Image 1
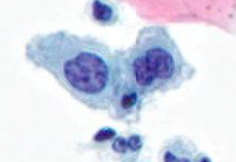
Pap test, light microscopy.
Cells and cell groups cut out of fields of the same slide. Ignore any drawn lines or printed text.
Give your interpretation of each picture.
High-grade squamous intraepithelial lesion (HSIL). Category: epithelial cell abnormality, squamous.
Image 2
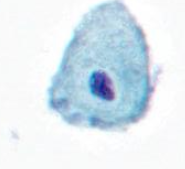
This shows intermediate squamous cell(s).
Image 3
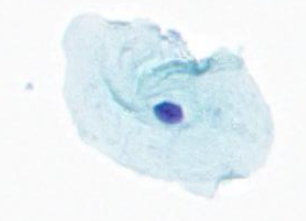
Seen here: intermediate squamous cell(s) (category: normal cellular component).
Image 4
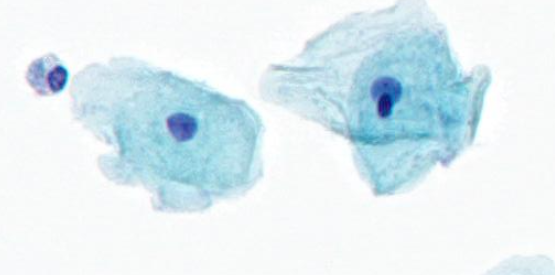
Intermediate squamous cell(s). Category: normal cellular component.